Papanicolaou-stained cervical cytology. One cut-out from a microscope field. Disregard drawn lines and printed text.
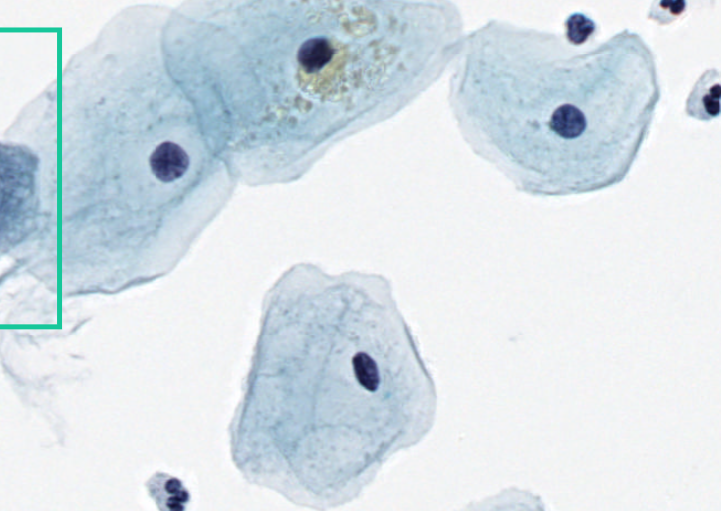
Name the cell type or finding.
The finding here is intermediate squamous cell(s).